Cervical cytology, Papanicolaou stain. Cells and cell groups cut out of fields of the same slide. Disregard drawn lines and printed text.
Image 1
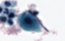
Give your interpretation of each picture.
Seen here: squamous metaplasia (category: non-neoplastic finding).
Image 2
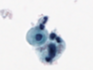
The finding here is parabasal cell(s).
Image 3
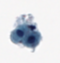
Read as basal cell(s).
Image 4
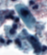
Squamous metaplasia. Category: non-neoplastic finding.
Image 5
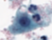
Squamous metaplasia. Category: non-neoplastic finding.